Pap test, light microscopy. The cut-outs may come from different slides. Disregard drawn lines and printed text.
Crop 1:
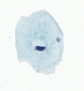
Interpretation: intermediate squamous cell(s).
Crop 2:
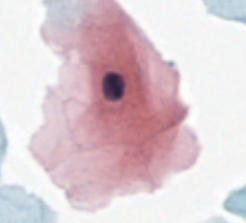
Superficial squamous cell(s). Category: normal cellular component.
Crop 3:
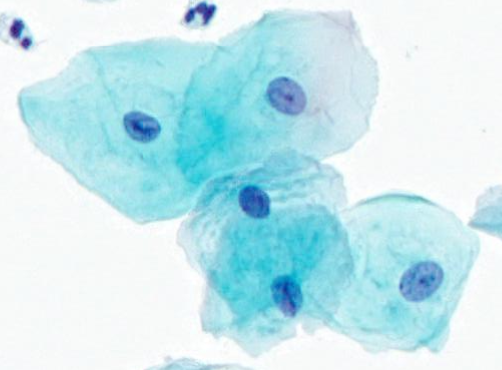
Seen here: intermediate squamous cell(s) (category: normal cellular component).
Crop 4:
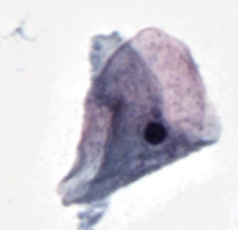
The finding here is superficial squamous cell(s).
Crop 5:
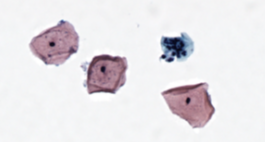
Superficial squamous cell(s). Category: normal cellular component.